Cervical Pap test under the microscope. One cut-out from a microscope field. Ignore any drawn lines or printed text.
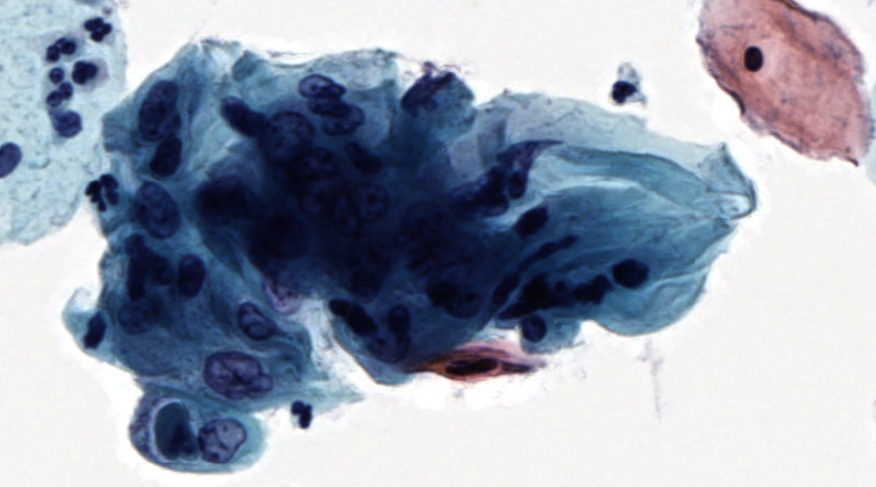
Finding: endocervical cell(s)
Category: normal cellular component